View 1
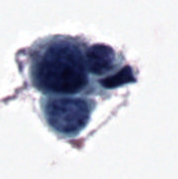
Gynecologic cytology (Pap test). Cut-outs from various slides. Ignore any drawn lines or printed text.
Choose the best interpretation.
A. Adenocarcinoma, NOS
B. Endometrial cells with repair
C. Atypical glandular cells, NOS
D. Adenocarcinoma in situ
C. Atypical glandular cells, NOS
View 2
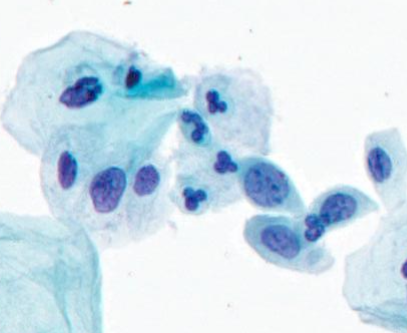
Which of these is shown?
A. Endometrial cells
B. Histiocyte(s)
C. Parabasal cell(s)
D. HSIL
D. HSIL
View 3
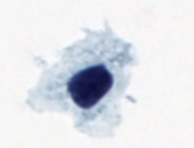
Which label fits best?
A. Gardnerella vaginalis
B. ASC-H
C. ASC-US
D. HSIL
B. ASC-H